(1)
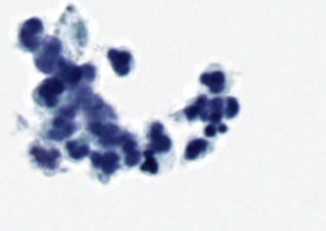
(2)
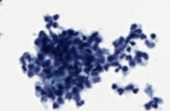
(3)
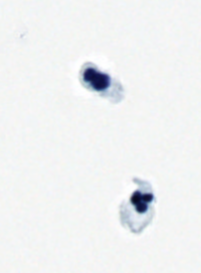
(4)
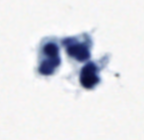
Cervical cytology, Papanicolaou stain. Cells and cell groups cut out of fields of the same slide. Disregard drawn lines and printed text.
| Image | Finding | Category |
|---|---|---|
| 1 | polymorphonuclear neutrophil(s) | - |
| 2 | polymorphonuclear neutrophil(s) | - |
| 3 | polymorphonuclear neutrophil(s) | - |
| 4 | polymorphonuclear neutrophil(s) | - |